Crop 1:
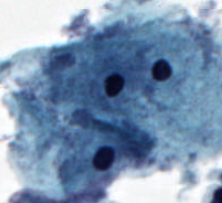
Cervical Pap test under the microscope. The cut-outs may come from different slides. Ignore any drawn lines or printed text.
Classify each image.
The finding here is superficial squamous cell(s).
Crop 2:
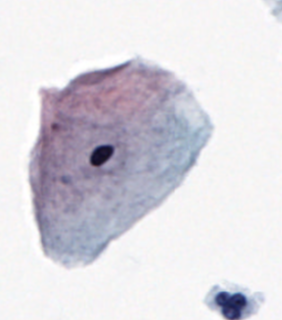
Interpretation: superficial squamous cell(s).
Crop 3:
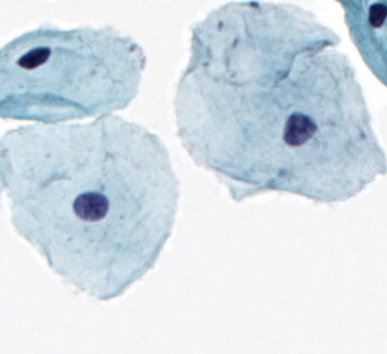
Intermediate squamous cell(s).
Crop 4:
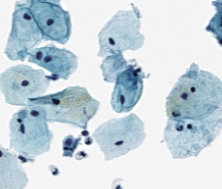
Interpretation: intermediate squamous cell(s).
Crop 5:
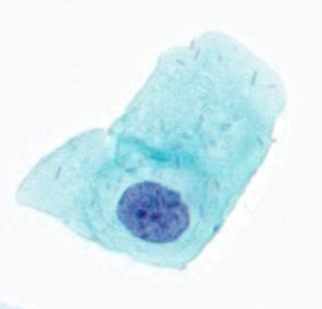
The finding here is LSIL.